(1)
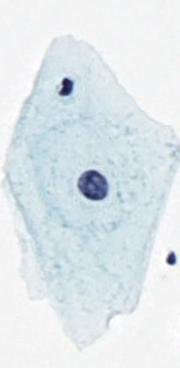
Papanicolaou-stained cervical cytology.
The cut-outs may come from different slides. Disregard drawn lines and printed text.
Interpretation: intermediate squamous cell(s).
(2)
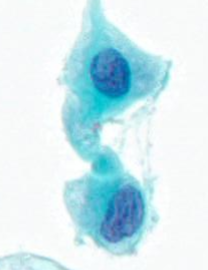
Read as atypical squamous cells, cannot exclude HSIL (ASC-H).
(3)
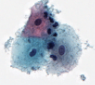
Superficial squamous cell(s).
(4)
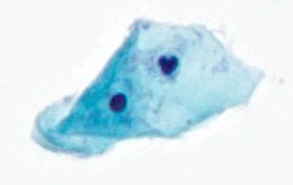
Superficial squamous cell(s). Category: normal cellular component.
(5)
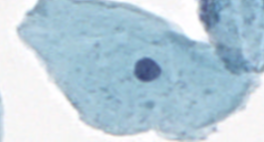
This shows intermediate squamous cell(s).
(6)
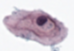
Read as ASC-US.
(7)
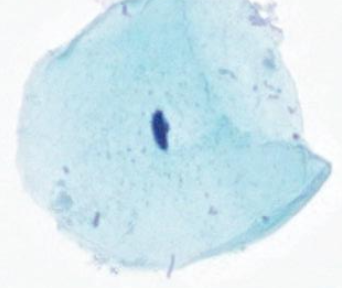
Read as superficial squamous cell(s).
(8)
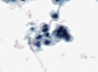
Interpretation: neutrophil(s).